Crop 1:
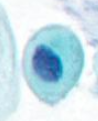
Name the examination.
Papanicolaou-stained cervical cytology.
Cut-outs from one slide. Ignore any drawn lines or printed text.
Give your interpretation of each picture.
This shows squamous metaplasia.
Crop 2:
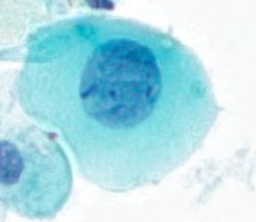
Interpretation: atypical squamous cells, cannot exclude HSIL (ASC-H).
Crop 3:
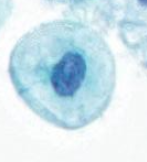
This shows atypical squamous cells, cannot exclude HSIL (ASC-H).